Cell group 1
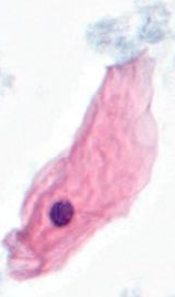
Cervical cytology, Papanicolaou stain.
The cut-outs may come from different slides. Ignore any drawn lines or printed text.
Superficial squamous cell(s). Category: normal cellular component.
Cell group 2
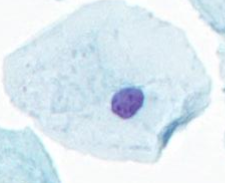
Seen here: intermediate squamous cell(s) (category: normal cellular component).
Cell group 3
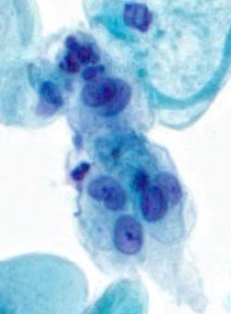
Squamous metaplasia.